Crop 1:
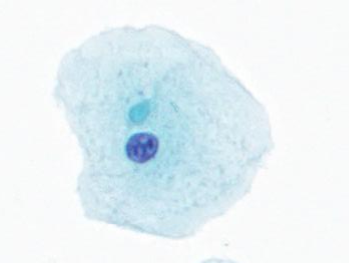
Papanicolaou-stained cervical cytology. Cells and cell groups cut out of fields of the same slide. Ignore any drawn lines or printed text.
{"finding": "intermediate squamous cell(s)", "category": "normal cellular component"}
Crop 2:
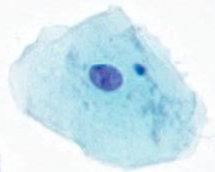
{"finding": "intermediate squamous cell(s)", "category": "normal cellular component"}
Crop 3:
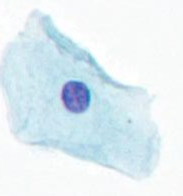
{"finding": "intermediate squamous cell(s)", "category": "normal cellular component"}
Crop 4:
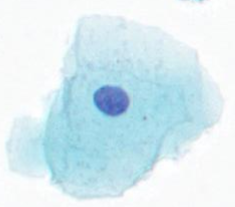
{"finding": "intermediate squamous cell(s)", "category": "normal cellular component"}
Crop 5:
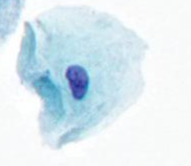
{"finding": "intermediate squamous cell(s)", "category": "normal cellular component"}